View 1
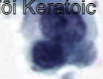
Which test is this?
Pap test, light microscopy.
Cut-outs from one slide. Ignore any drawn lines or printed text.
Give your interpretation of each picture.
The finding here is ASC-H.
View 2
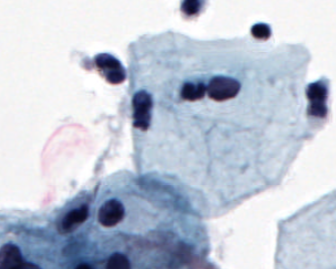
Intermediate squamous cell(s).
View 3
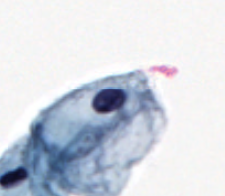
Seen here: intermediate squamous cell(s) (category: normal cellular component).
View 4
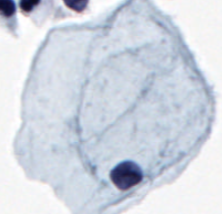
Intermediate squamous cell(s). Category: normal cellular component.
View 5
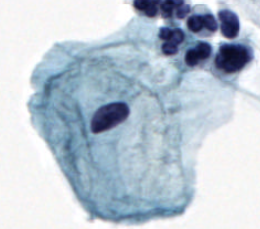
Seen here: intermediate squamous cell(s) (category: normal cellular component).